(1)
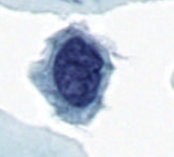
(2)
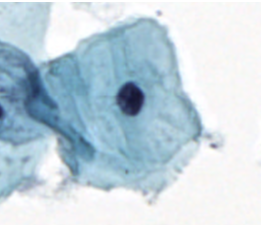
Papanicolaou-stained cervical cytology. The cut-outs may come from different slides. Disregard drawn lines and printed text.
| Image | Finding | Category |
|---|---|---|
| 1 | atypical squamous cells, cannot exclude HSIL (ASC-H) | epithelial cell abnormality, squamous |
| 2 | superficial squamous cell(s) | normal cellular component |